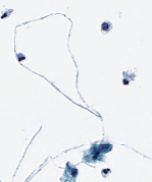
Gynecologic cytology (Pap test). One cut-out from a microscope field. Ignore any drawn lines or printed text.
{"finding": "Candida spp.", "category": "organism"}